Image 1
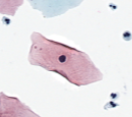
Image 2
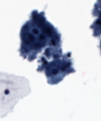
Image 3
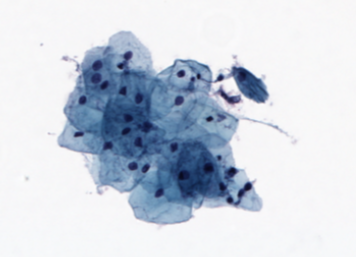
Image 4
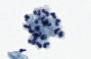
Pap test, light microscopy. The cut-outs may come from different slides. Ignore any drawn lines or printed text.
Image 1: superficial squamous cell(s)
Image 2: Gardnerella vaginalis
Image 3: intermediate squamous cell(s)
Image 4: neutrophil(s)